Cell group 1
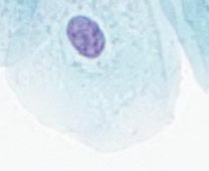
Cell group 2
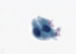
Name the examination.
Cervical Pap test under the microscope.
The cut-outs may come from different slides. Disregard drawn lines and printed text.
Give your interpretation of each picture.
Cell group 1: intermediate squamous cell(s)
Cell group 2: squamous metaplasia